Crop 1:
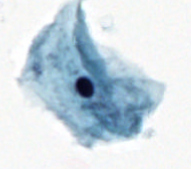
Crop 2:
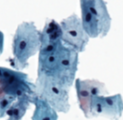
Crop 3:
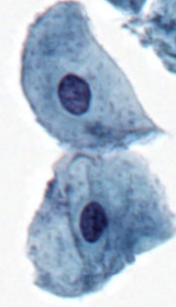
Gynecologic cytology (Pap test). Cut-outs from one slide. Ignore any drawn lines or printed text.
Crop 1: superficial squamous cell(s)
Crop 2: intermediate squamous cell(s)
Crop 3: intermediate squamous cell(s)